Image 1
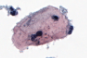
Papanicolaou-stained cervical cytology.
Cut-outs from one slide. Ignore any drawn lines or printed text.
{"finding": "superficial squamous cell(s)", "category": "normal cellular component"}
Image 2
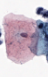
{"finding": "superficial squamous cell(s)", "category": "normal cellular component"}
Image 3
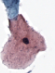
{"finding": "superficial squamous cell(s)", "category": "normal cellular component"}
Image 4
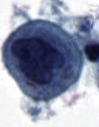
{"finding": "ASC-H", "category": "epithelial cell abnormality, squamous"}
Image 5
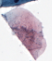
{"finding": "superficial squamous cell(s)", "category": "normal cellular component"}
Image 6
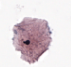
{"finding": "superficial squamous cell(s)", "category": "normal cellular component"}
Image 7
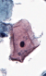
{"finding": "superficial squamous cell(s)", "category": "normal cellular component"}
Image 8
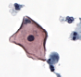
{"finding": "superficial squamous cell(s)", "category": "normal cellular component"}